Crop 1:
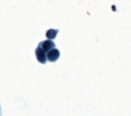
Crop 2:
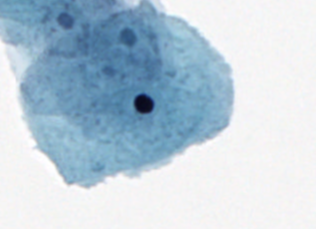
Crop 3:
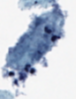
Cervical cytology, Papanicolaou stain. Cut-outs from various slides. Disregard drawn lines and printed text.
Crop 1: atypical glandular cells, favor neoplastic (AGC-FN)
Crop 2: superficial squamous cell(s)
Crop 3: shift in flora suggestive of bacterial vaginosis